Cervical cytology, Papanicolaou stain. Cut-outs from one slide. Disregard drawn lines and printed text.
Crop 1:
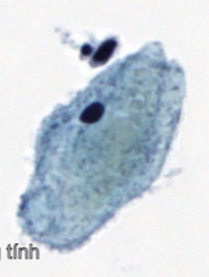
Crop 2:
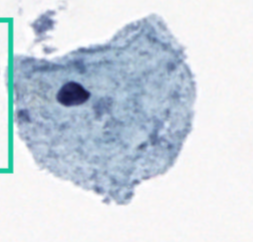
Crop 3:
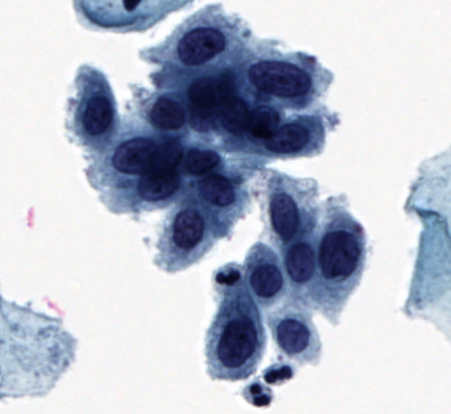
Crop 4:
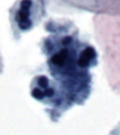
{"crop_1": "superficial squamous cell(s)", "crop_2": "intermediate squamous cell(s)", "crop_3": "squamous metaplasia", "crop_4": "neutrophil(s)"}